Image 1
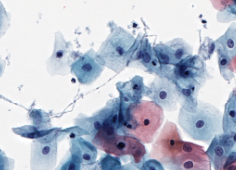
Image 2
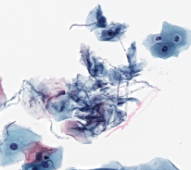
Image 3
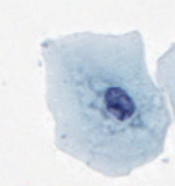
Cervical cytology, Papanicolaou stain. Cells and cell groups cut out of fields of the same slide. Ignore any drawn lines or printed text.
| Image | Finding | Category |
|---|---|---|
| 1 | fungal organisms morphologically consistent with Candida spp. | organism |
| 2 | fungal organisms morphologically consistent with Candida spp. | organism |
| 3 | intermediate squamous cell(s) | normal cellular component |